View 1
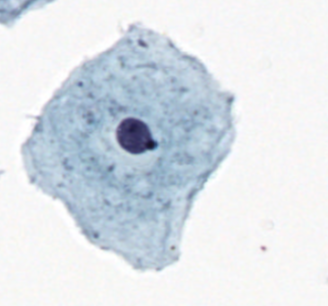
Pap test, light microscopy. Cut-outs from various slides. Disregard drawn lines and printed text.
Finding: intermediate squamous cell(s)
Category: normal cellular component
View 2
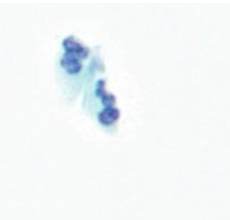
Finding: polymorphonuclear neutrophil(s)
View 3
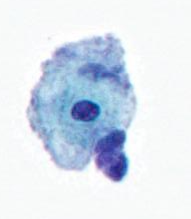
Finding: shift in flora suggestive of bacterial vaginosis
Category: organism
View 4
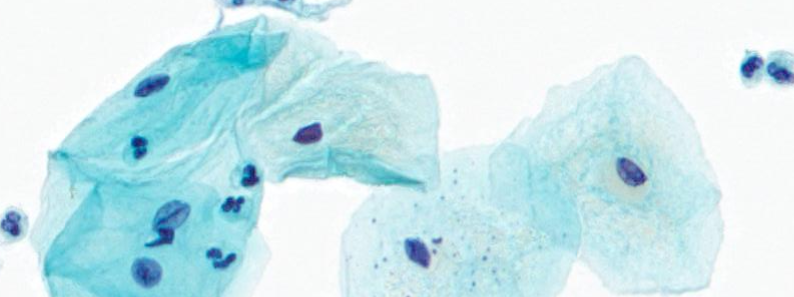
Finding: intermediate squamous cell(s)
Category: normal cellular component
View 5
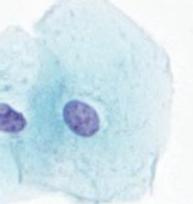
Finding: intermediate squamous cell(s)
Category: normal cellular component
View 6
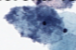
Finding: shift in flora suggestive of bacterial vaginosis
Category: organism
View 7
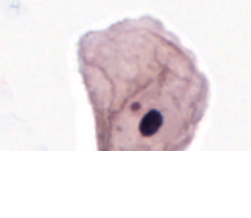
Finding: superficial squamous cell(s)
Category: normal cellular component
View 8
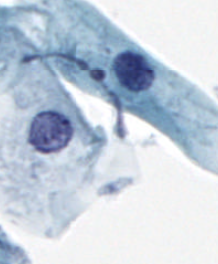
Finding: fungal organisms morphologically consistent with Candida spp.
Category: organism